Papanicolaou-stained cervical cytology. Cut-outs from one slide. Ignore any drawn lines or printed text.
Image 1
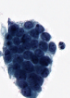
This shows endometrial cells.
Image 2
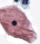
Read as superficial squamous cell(s).
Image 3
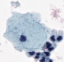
Interpretation: intermediate squamous cell(s).